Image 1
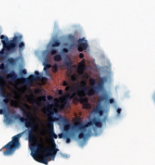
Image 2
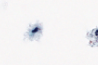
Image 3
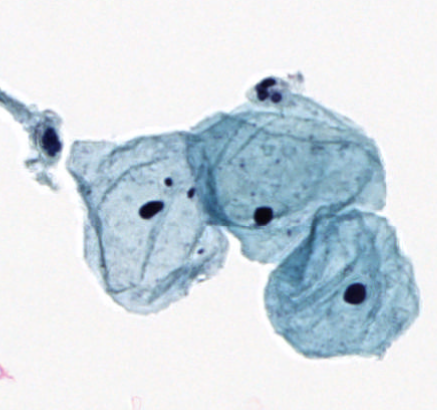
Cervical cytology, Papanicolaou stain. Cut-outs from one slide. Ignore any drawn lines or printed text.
Image 1: keratotic change
Image 2: polymorphonuclear neutrophil(s)
Image 3: intermediate squamous cell(s)